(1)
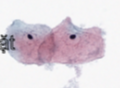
Pap test, light microscopy.
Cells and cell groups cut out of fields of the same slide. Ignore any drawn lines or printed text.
{"finding": "superficial squamous cell(s)", "category": "normal cellular component"}
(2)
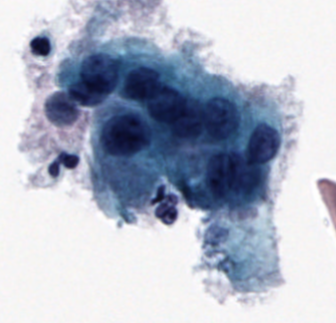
{"finding": "parabasal cell(s)", "category": "normal cellular component"}
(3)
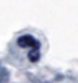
{"finding": "neutrophil(s)"}